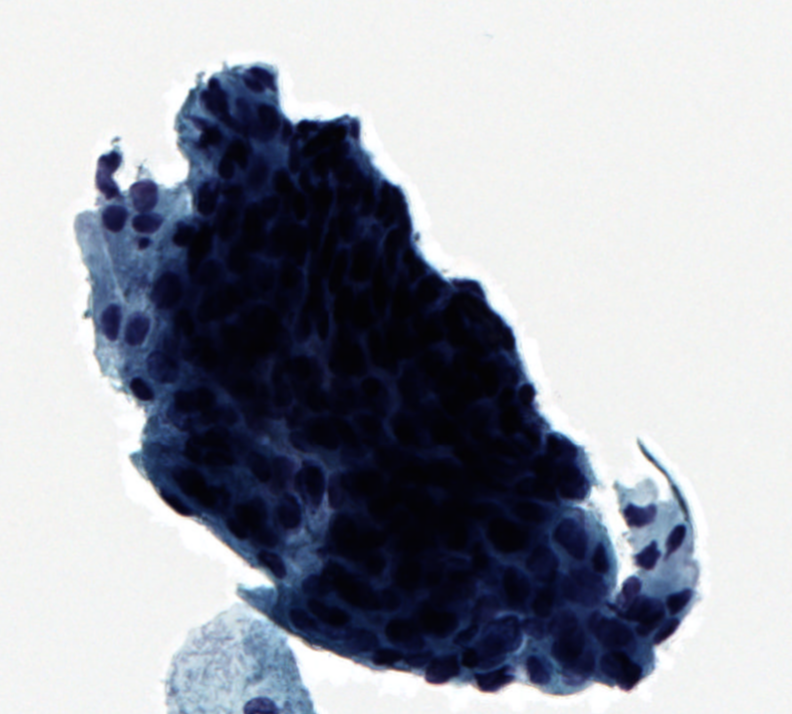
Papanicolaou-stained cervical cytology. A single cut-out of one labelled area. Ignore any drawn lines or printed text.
{"finding": "endocervical cell(s)", "category": "normal cellular component"}